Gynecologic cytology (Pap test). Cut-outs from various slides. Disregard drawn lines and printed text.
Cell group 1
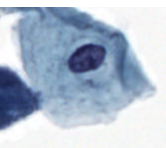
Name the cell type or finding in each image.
The finding here is intermediate squamous cell(s).
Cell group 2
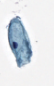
Read as intermediate squamous cell(s).
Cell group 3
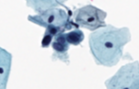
Seen here: squamous metaplasia (category: non-neoplastic finding).
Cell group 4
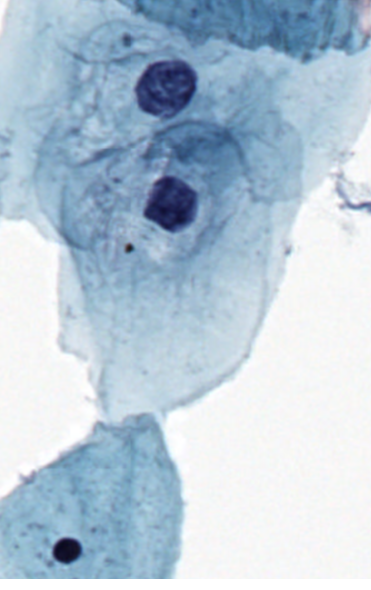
Read as intermediate squamous cell(s).